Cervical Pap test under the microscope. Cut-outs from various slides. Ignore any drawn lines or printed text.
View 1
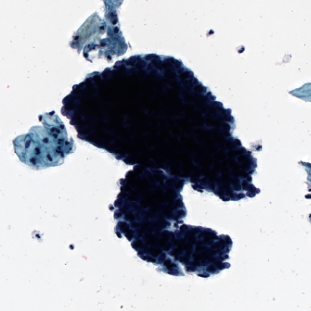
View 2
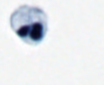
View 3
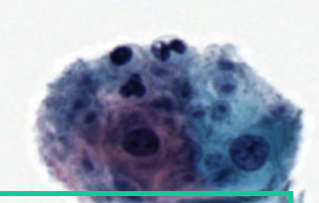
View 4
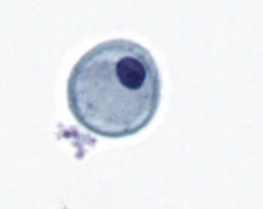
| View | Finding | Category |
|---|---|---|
| 1 | atypical glandular cells, NOS | epithelial cell abnormality, glandular |
| 2 | polymorphonuclear neutrophil(s) | - |
| 3 | Gardnerella vaginalis | organism |
| 4 | parabasal cell(s) | normal cellular component |